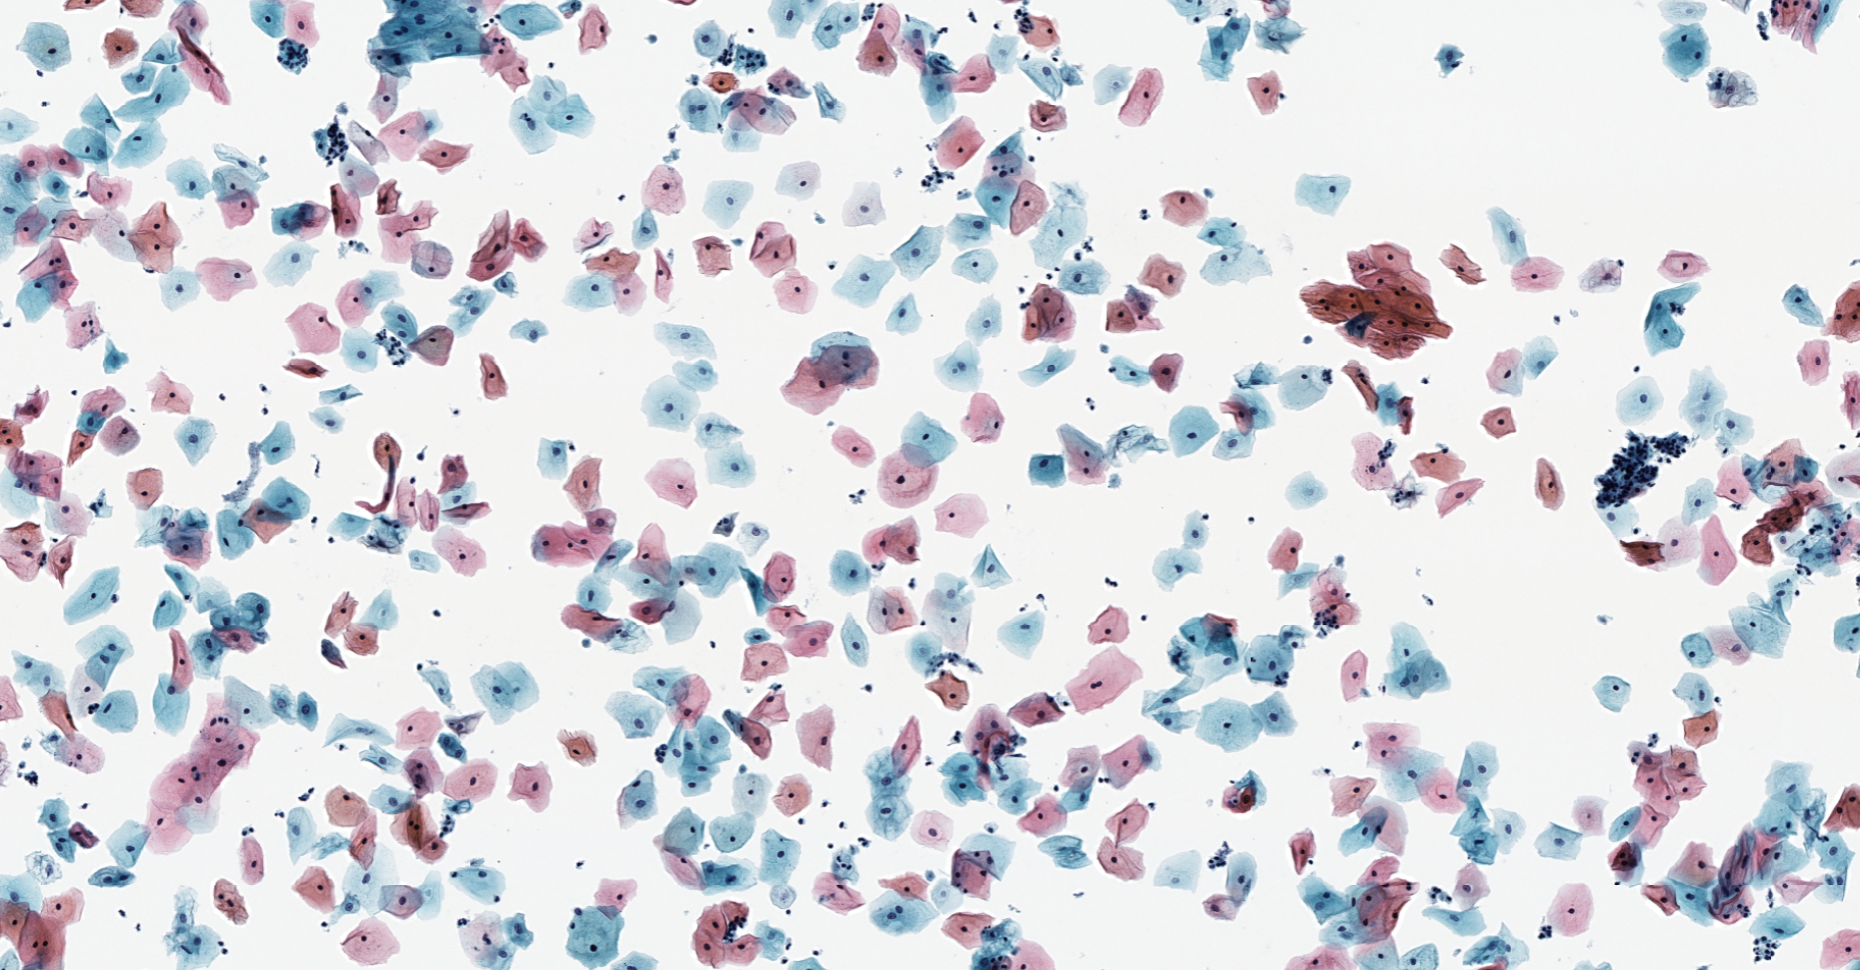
Papanicolaou-stained cervical cytology.
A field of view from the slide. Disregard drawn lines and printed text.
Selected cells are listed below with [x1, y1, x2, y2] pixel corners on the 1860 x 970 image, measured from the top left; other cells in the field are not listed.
Superficial squamous cell(s) at [796, 371, 1032, 574]